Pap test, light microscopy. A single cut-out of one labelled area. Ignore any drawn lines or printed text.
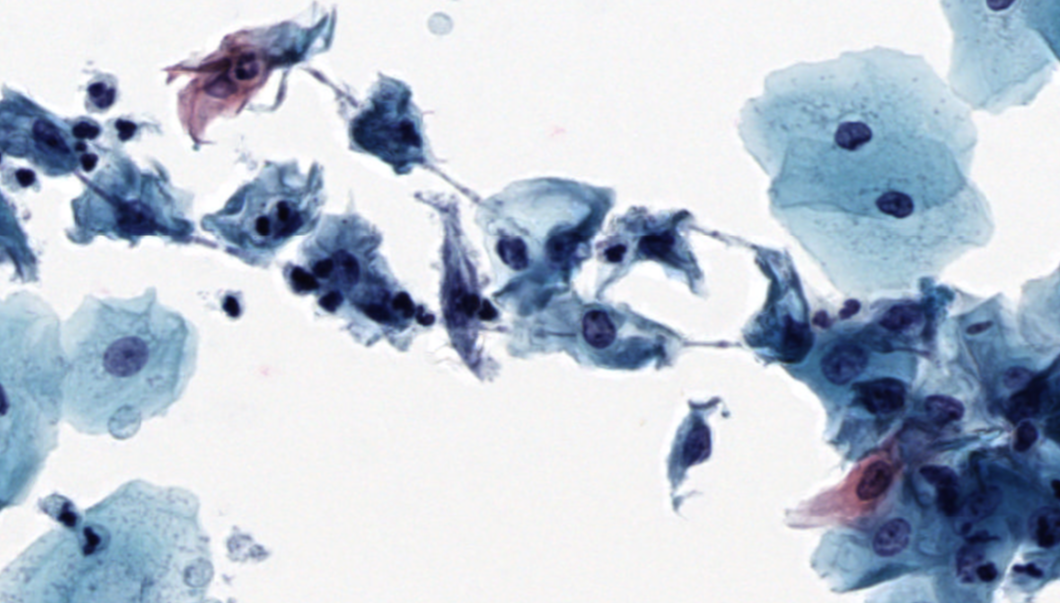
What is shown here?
Read as Candida spp.